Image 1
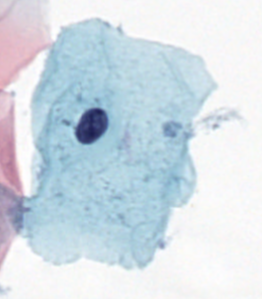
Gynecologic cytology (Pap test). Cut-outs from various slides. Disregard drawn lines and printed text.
Finding: intermediate squamous cell(s)
Category: normal cellular component
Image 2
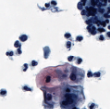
Finding: Trichomonas vaginalis
Category: organism
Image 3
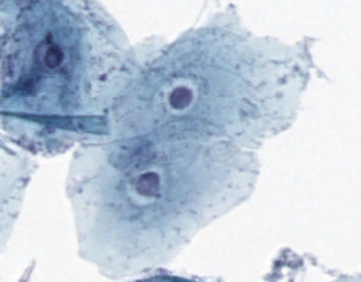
Finding: squamous cell(s) with a perinuclear halo
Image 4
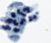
Finding: neutrophil(s)
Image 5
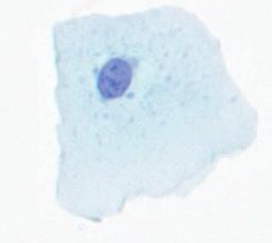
Finding: intermediate squamous cell(s)
Category: normal cellular component